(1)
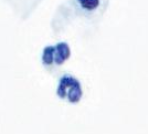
Cervical cytology, Papanicolaou stain.
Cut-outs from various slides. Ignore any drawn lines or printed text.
Neutrophil(s).
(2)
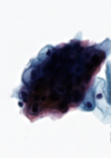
The finding here is ASC-US.